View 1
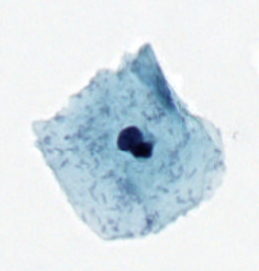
Cervical cytology, Papanicolaou stain.
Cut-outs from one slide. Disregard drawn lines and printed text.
Read as intermediate squamous cell(s).
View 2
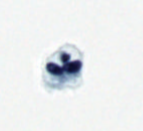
The finding here is polymorphonuclear neutrophil(s).
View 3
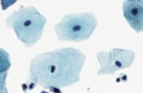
The finding here is superficial squamous cell(s).
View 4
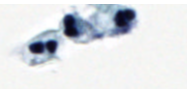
Polymorphonuclear neutrophil(s).
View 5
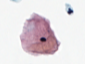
This shows superficial squamous cell(s).
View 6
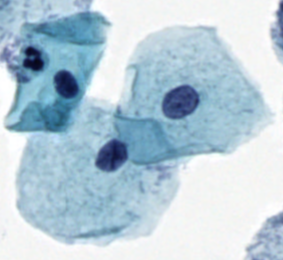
This shows intermediate squamous cell(s).